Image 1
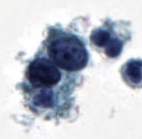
Gynecologic cytology (Pap test).
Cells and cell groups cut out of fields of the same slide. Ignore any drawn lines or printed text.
{"finding": "HSIL", "category": "epithelial cell abnormality, squamous"}
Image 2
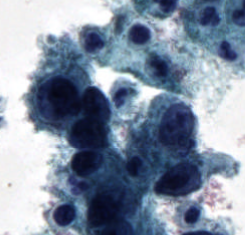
{"finding": "HSIL", "category": "epithelial cell abnormality, squamous"}
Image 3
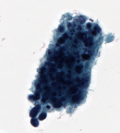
{"finding": "HSIL", "category": "epithelial cell abnormality, squamous"}
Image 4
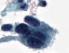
{"finding": "ASC-H", "category": "epithelial cell abnormality, squamous"}
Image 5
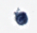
{"finding": "ASC-H", "category": "epithelial cell abnormality, squamous"}